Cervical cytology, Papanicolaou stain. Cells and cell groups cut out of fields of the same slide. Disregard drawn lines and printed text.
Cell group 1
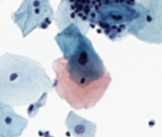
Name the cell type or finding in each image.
Read as LSIL.
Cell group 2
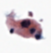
Read as ASC-US.
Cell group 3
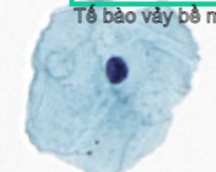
Interpretation: intermediate squamous cell(s).
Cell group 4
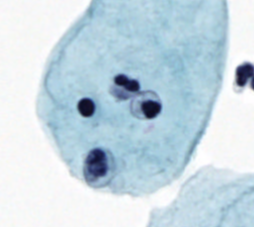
Interpretation: superficial squamous cell(s).
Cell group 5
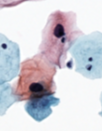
LSIL. Category: epithelial cell abnormality, squamous.